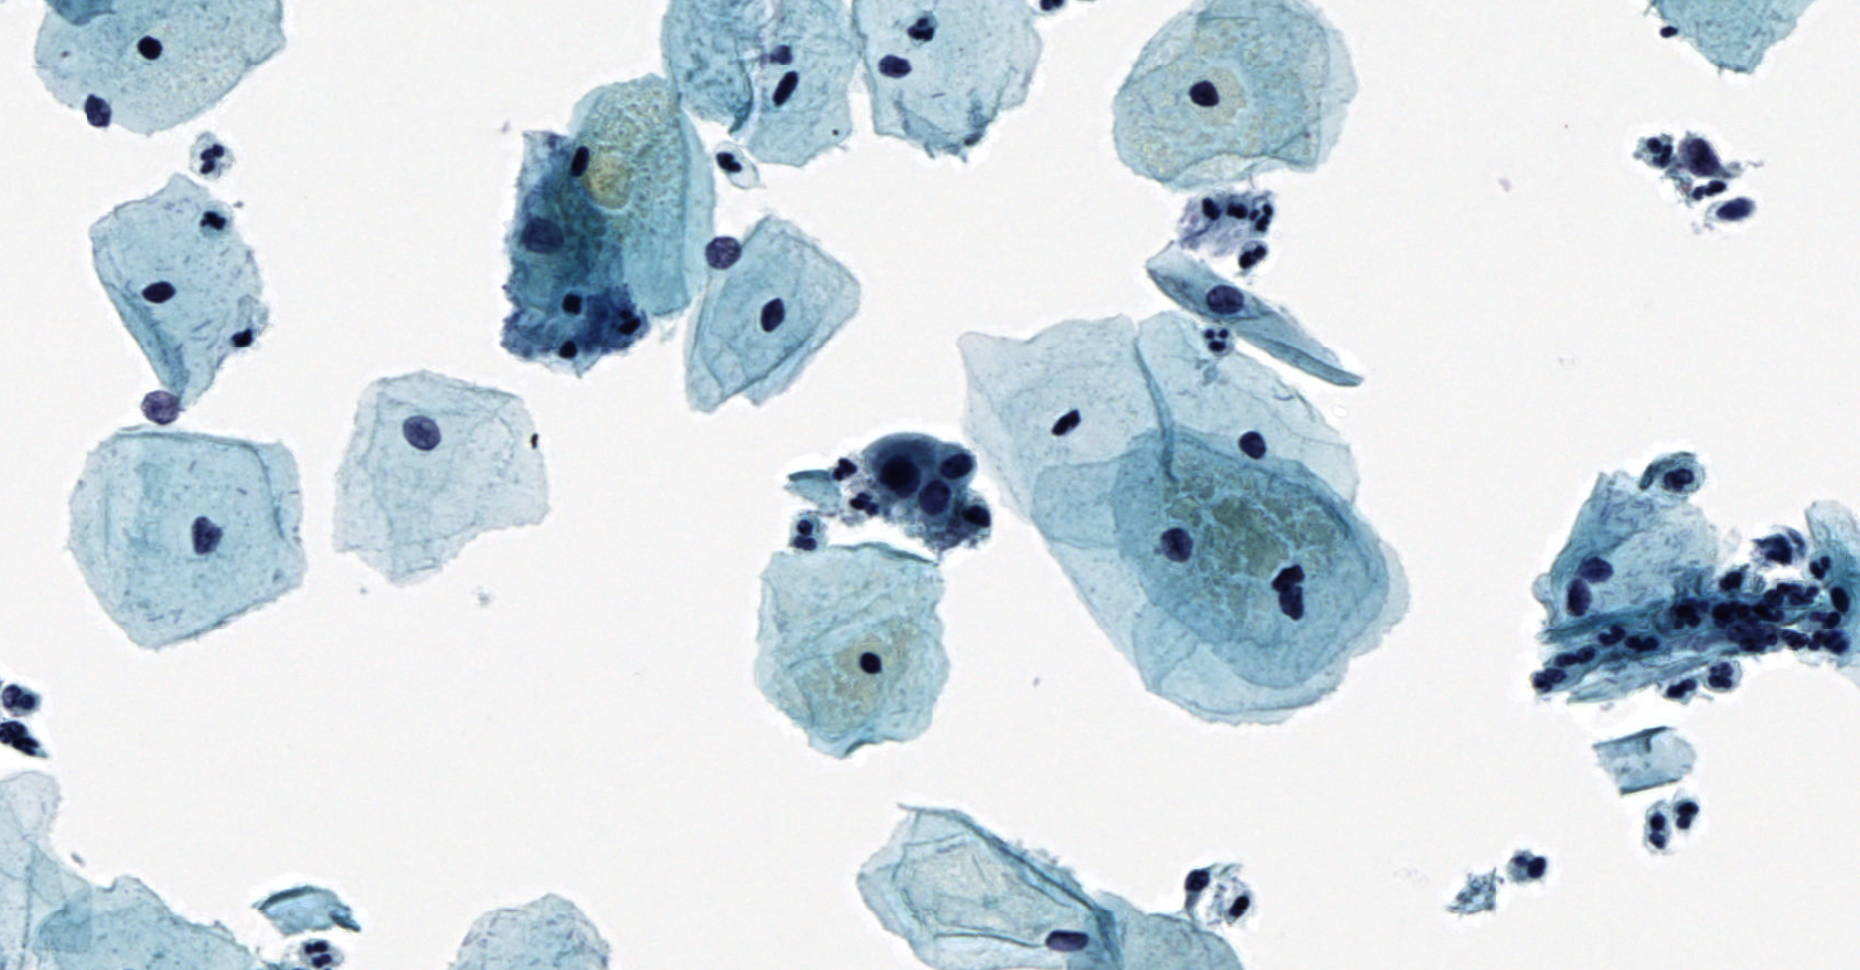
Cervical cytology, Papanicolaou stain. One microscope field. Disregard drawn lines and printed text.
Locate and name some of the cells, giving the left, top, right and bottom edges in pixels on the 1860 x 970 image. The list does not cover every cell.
1. Intermediate squamous cell(s): left=52, top=399, right=312, bottom=665
2. Intermediate squamous cell(s): left=326, top=325, right=587, bottom=602
3. Intermediate squamous cell(s): left=659, top=216, right=853, bottom=406
4. Intermediate squamous cell(s): left=732, top=534, right=991, bottom=783
5. Intermediate squamous cell(s): left=939, top=320, right=1417, bottom=725
6. Intermediate squamous cell(s): left=1076, top=0, right=1457, bottom=201